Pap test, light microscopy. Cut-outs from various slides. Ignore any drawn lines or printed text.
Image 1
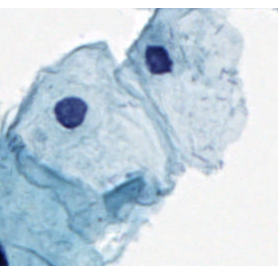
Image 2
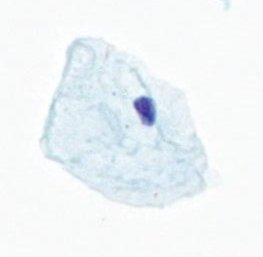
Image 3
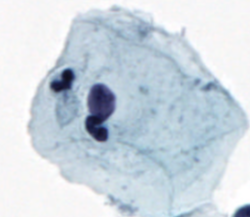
Image 1: intermediate squamous cell(s)
Image 2: superficial squamous cell(s)
Image 3: intermediate squamous cell(s)